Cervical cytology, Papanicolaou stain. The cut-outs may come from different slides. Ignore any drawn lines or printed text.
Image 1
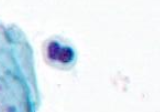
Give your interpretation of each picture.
Neutrophil(s).
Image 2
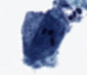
Seen here: shift in flora suggestive of bacterial vaginosis (category: organism).
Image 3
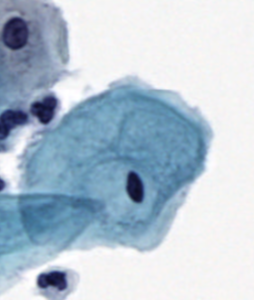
Seen here: superficial squamous cell(s) (category: normal cellular component).
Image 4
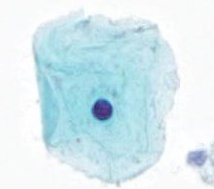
Superficial squamous cell(s). Category: normal cellular component.
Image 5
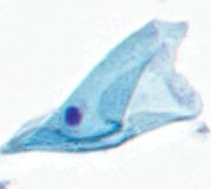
This shows superficial squamous cell(s).
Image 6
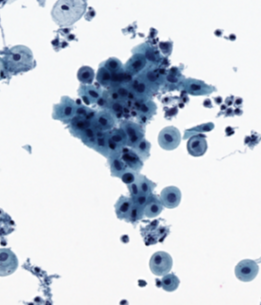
Interpretation: squamous metaplasia.